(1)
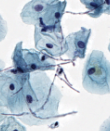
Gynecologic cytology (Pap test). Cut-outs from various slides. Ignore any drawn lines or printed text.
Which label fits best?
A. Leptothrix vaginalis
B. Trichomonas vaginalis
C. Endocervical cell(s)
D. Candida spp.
D. Candida spp.
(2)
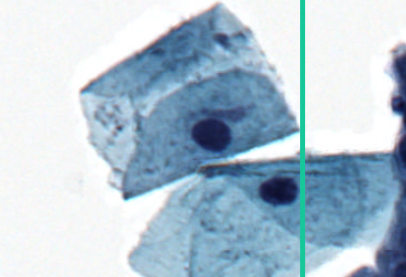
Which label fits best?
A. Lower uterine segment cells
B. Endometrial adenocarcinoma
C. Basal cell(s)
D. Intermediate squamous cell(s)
D. Intermediate squamous cell(s)
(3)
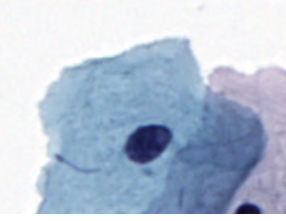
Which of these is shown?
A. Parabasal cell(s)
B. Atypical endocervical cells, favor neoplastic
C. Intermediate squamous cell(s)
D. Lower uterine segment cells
C. Intermediate squamous cell(s)